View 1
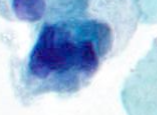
Gynecologic cytology (Pap test).
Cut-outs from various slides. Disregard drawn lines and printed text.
Finding: endocervical cell(s)
Category: normal cellular component
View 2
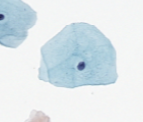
Finding: superficial squamous cell(s)
Category: normal cellular component
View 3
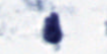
Finding: neutrophil(s)
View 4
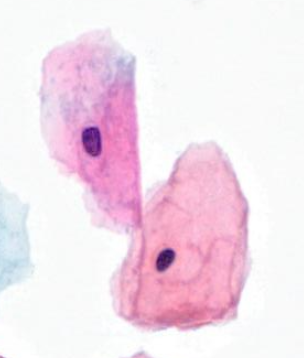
Finding: superficial squamous cell(s)
Category: normal cellular component
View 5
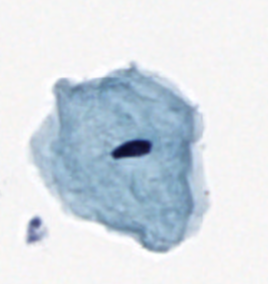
Finding: superficial squamous cell(s)
Category: normal cellular component